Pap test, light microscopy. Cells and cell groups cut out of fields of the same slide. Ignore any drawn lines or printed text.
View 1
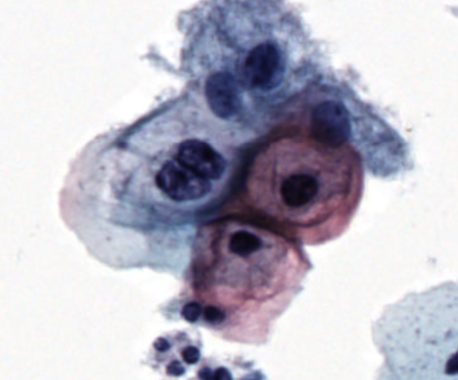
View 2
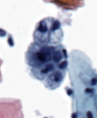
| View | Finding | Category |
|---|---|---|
| 1 | LSIL | epithelial cell abnormality, squamous |
| 2 | endometrial cells | - |